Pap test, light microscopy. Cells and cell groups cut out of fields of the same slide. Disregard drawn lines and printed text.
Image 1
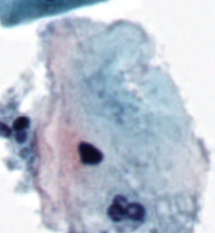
The finding here is superficial squamous cell(s).
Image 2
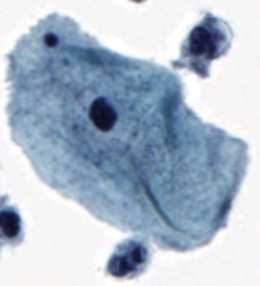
Interpretation: superficial squamous cell(s).
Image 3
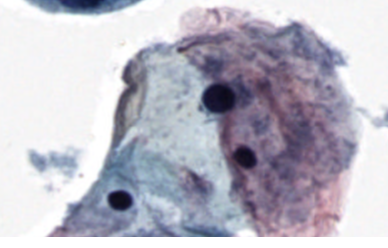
Seen here: superficial squamous cell(s) (category: normal cellular component).
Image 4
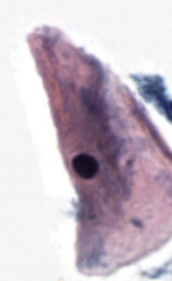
Interpretation: superficial squamous cell(s).
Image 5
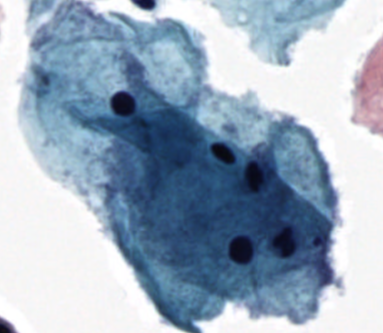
The finding here is superficial squamous cell(s).